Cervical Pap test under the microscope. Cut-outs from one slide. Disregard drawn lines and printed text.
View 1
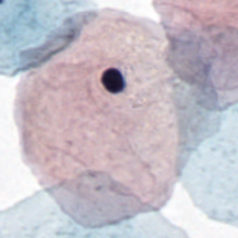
This shows superficial squamous cell(s).
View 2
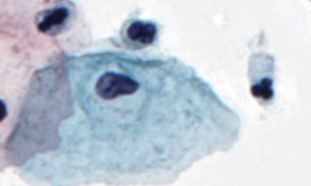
Read as intermediate squamous cell(s).
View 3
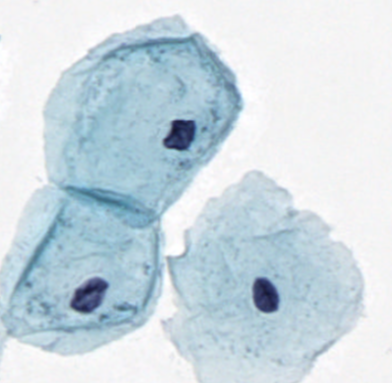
Seen here: intermediate squamous cell(s) (category: normal cellular component).
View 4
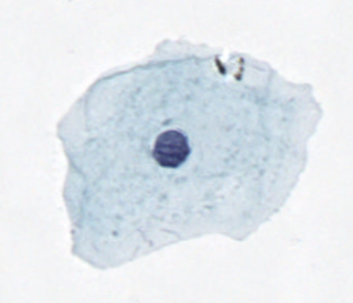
Seen here: intermediate squamous cell(s) (category: normal cellular component).
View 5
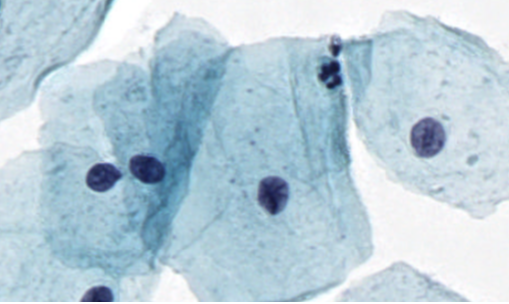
This shows intermediate squamous cell(s).
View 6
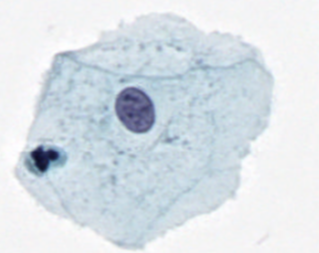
Intermediate squamous cell(s).
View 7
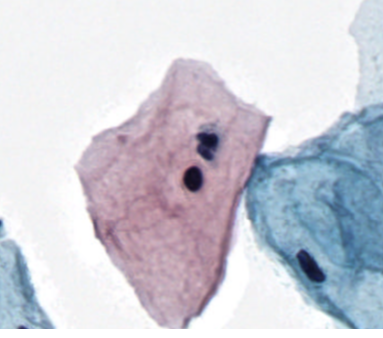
Read as superficial squamous cell(s).
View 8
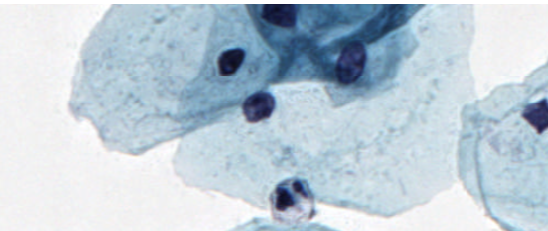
Interpretation: superficial squamous cell(s).